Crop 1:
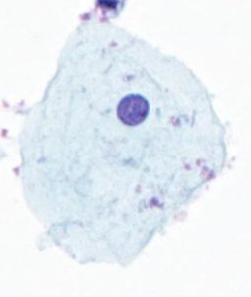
Cervical cytology, Papanicolaou stain.
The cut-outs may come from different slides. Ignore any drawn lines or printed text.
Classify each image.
The finding here is intermediate squamous cell(s).
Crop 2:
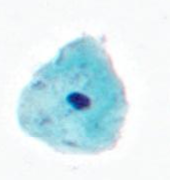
The finding here is superficial squamous cell(s).
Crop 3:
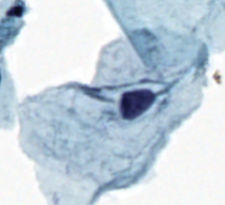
Seen here: intermediate squamous cell(s) (category: normal cellular component).
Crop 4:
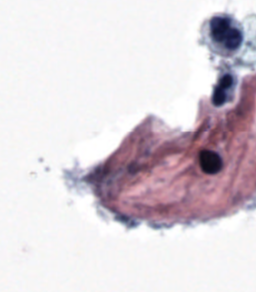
Superficial squamous cell(s).
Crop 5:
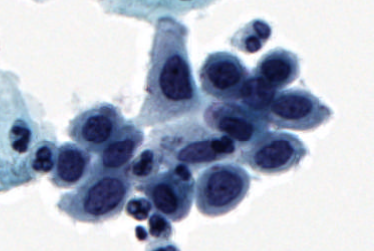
HSIL. Category: epithelial cell abnormality, squamous.